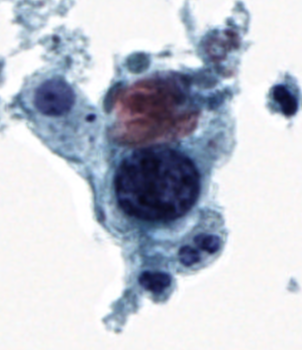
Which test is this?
Pap test, light microscopy.
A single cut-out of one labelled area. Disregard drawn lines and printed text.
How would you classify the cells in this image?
HSIL. Category: epithelial cell abnormality, squamous.